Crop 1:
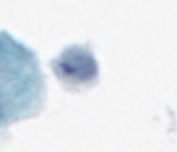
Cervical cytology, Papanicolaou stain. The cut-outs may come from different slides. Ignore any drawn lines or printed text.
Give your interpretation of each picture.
The finding here is Trichomonas vaginalis.
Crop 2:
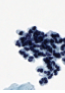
This shows polymorphonuclear neutrophil(s).
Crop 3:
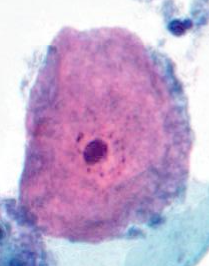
Superficial squamous cell(s).
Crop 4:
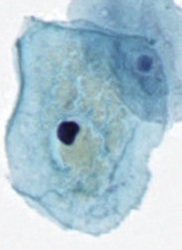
Read as intermediate squamous cell(s).